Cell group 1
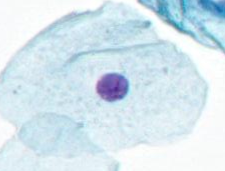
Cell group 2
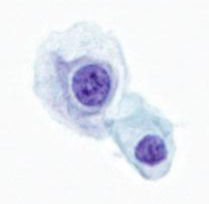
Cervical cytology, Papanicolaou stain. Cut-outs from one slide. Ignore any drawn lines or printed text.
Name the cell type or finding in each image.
Cell group 1: intermediate squamous cell(s)
Cell group 2: low-grade squamous intraepithelial lesion (LSIL)